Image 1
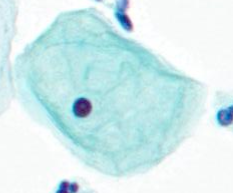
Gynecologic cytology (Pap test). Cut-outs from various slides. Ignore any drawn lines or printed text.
The finding here is superficial squamous cell(s).
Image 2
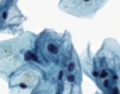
Atypical squamous cells of undetermined significance (ASC-US).
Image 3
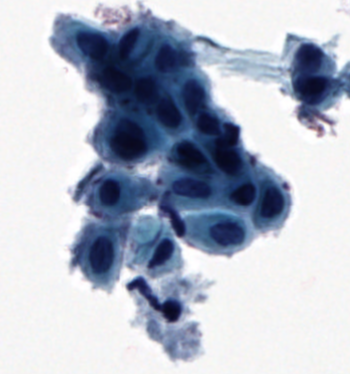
Interpretation: squamous metaplasia.